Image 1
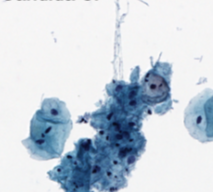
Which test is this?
Papanicolaou-stained cervical cytology.
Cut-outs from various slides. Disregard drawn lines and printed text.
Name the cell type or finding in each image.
Read as Candida spp.
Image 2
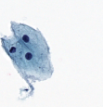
Intermediate squamous cell(s). Category: normal cellular component.
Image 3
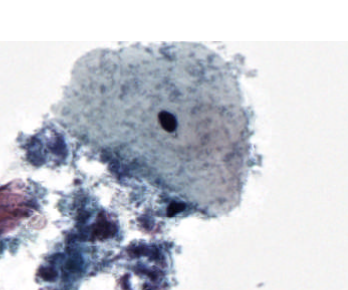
This shows superficial squamous cell(s).